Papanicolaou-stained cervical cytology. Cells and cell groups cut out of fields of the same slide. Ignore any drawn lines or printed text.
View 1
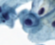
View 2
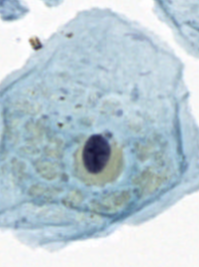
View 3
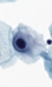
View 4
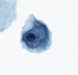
{"view_1": "ASC-US", "view_2": "intermediate squamous cell(s)", "view_3": "ASC-US", "view_4": "LSIL"}